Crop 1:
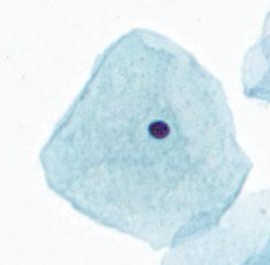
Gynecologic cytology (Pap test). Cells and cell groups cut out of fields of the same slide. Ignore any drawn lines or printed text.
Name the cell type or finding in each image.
The finding here is superficial squamous cell(s).
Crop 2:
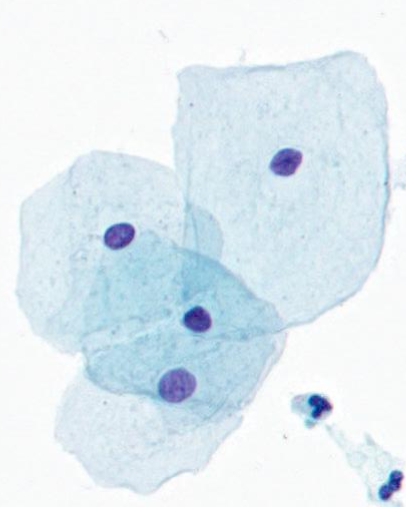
This shows intermediate squamous cell(s).
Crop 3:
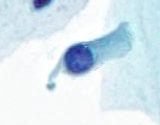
Endocervical glandular cell(s). Category: normal cellular component.
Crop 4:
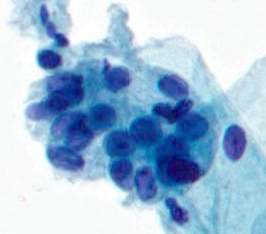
Interpretation: endocervical glandular cell(s).
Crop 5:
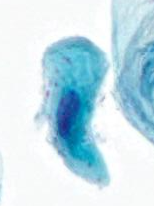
Read as squamous metaplasia.